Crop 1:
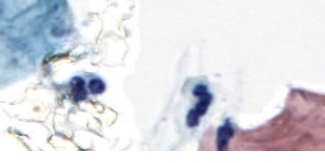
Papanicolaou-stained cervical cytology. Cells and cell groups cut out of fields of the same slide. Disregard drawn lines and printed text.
{"finding": "neutrophil(s)"}
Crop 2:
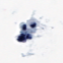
{"finding": "neutrophil(s)"}
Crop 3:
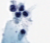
{"finding": "neutrophil(s)"}